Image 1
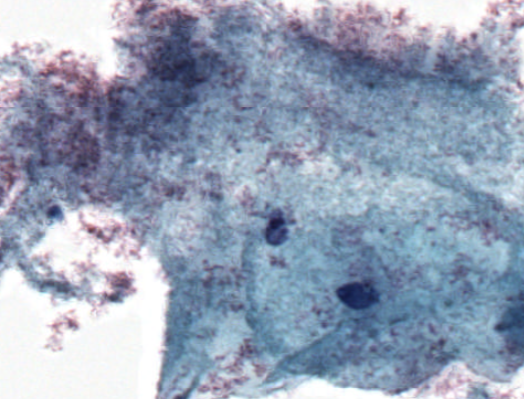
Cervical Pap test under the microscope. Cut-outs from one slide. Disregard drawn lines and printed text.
This shows intermediate squamous cell(s).
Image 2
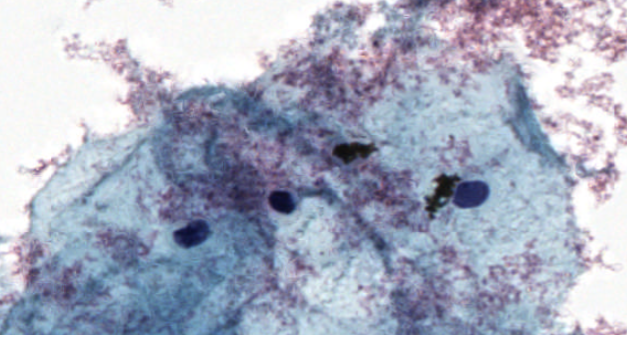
This shows intermediate squamous cell(s).